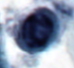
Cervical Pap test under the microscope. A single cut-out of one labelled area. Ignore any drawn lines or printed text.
This shows high-grade squamous intraepithelial lesion (HSIL).